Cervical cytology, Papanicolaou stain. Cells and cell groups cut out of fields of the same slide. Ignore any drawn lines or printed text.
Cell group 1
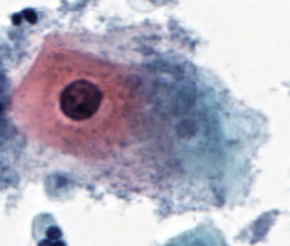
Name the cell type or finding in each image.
The finding here is Gardnerella vaginalis.
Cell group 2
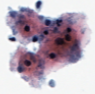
Interpretation: Gardnerella vaginalis.
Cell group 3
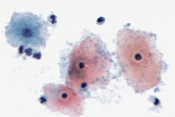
Read as Gardnerella vaginalis.
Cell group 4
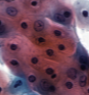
The finding here is keratotic change.
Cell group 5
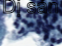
Read as neutrophil(s).
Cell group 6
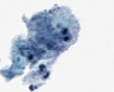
Seen here: Gardnerella vaginalis (category: organism).